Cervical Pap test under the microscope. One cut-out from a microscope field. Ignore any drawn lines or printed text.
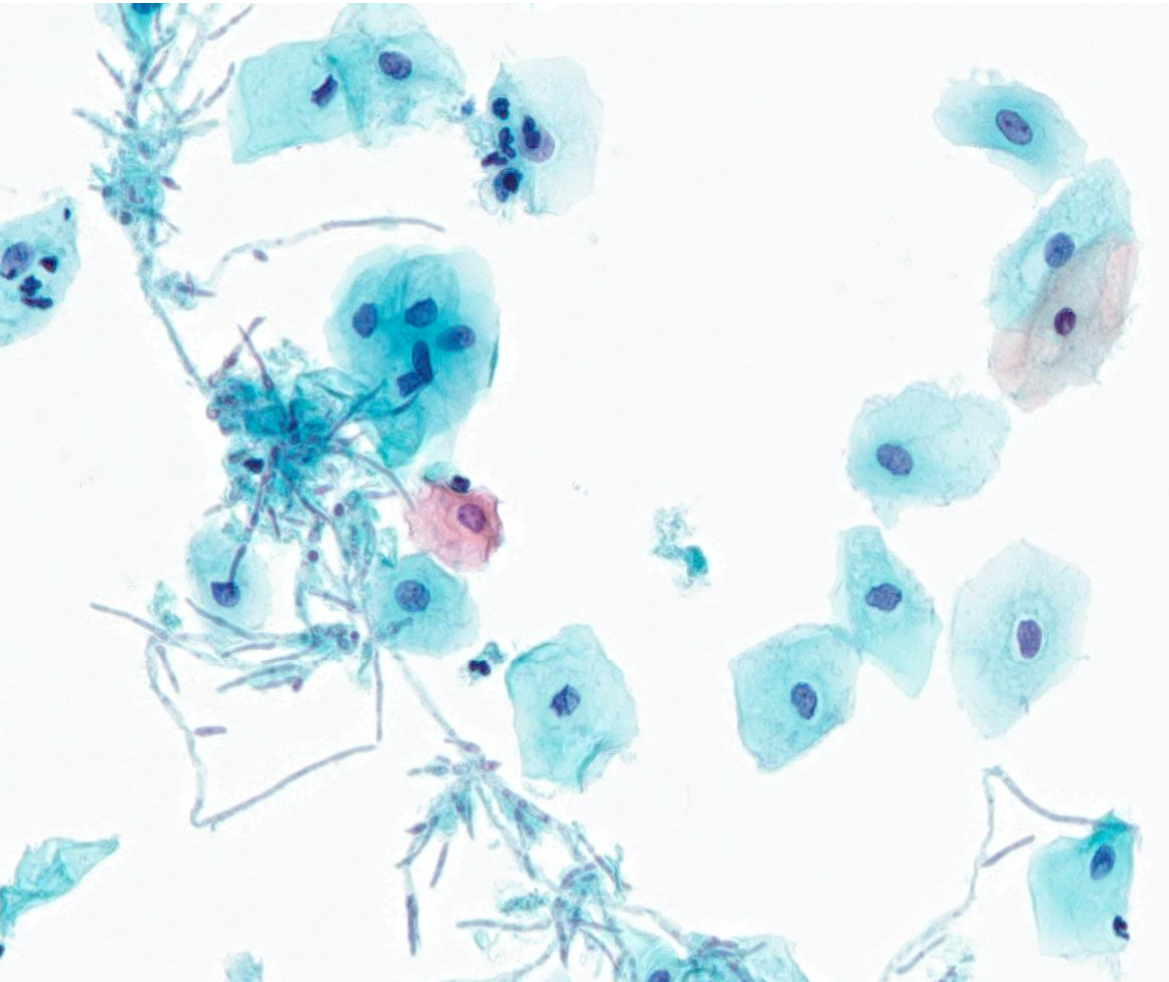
Fungal organisms morphologically consistent with Candida spp. Category: organism.